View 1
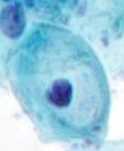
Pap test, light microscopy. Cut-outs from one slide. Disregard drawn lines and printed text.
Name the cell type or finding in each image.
Squamous metaplasia.
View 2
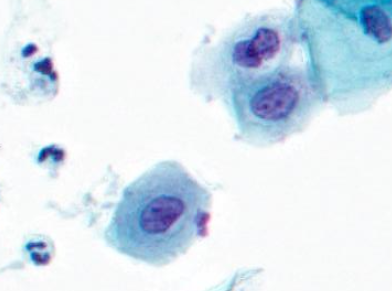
The finding here is low-grade squamous intraepithelial lesion (LSIL).
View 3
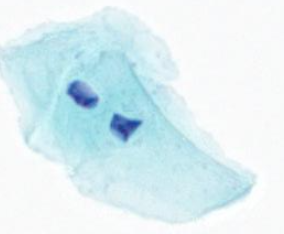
Superficial squamous cell(s). Category: normal cellular component.